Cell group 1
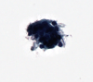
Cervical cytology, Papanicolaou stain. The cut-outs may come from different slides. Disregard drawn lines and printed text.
This shows atypical glandular cells, not otherwise specified (AGC-NOS).
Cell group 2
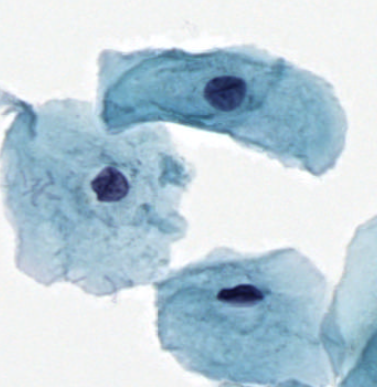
Intermediate squamous cell(s).
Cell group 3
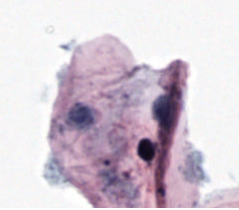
Seen here: superficial squamous cell(s) (category: normal cellular component).